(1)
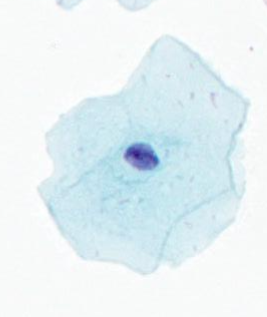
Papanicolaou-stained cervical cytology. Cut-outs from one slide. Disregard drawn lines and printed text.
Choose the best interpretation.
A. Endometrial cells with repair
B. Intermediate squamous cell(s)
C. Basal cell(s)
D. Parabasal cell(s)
B. Intermediate squamous cell(s)
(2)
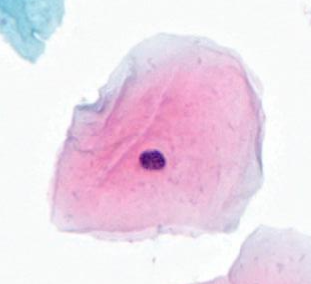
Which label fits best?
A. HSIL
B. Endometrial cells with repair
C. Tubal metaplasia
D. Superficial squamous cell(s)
D. Superficial squamous cell(s)
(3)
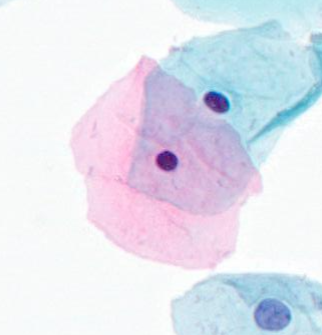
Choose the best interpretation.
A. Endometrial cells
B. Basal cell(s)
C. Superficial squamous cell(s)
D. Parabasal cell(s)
C. Superficial squamous cell(s)